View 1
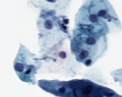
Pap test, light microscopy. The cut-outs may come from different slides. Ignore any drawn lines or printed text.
Finding: fungal organisms morphologically consistent with Candida spp.
Category: organism
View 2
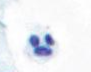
Finding: neutrophil(s)
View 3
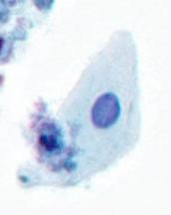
Finding: intermediate squamous cell(s)
Category: normal cellular component
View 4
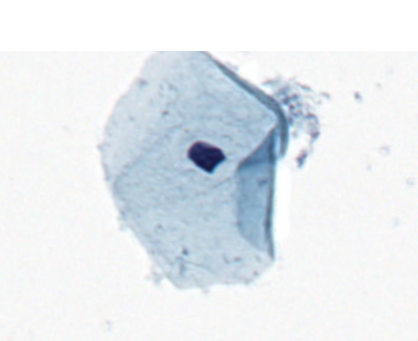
Finding: superficial squamous cell(s)
Category: normal cellular component
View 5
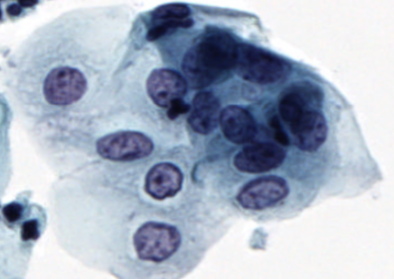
Finding: ASC-H
Category: epithelial cell abnormality, squamous